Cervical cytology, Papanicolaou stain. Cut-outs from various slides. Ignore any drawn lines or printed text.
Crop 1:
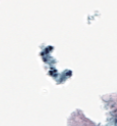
Read as polymorphonuclear neutrophil(s).
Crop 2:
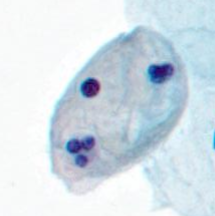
The finding here is superficial squamous cell(s).